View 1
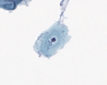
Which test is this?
Cervical cytology, Papanicolaou stain.
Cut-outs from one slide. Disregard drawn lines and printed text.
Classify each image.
This shows squamous cell(s) with a perinuclear halo.
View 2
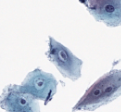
This shows squamous cell(s) with a perinuclear halo.
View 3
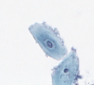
This shows squamous cell(s) with a perinuclear halo.
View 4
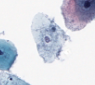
Interpretation: squamous cell(s) with a perinuclear halo.
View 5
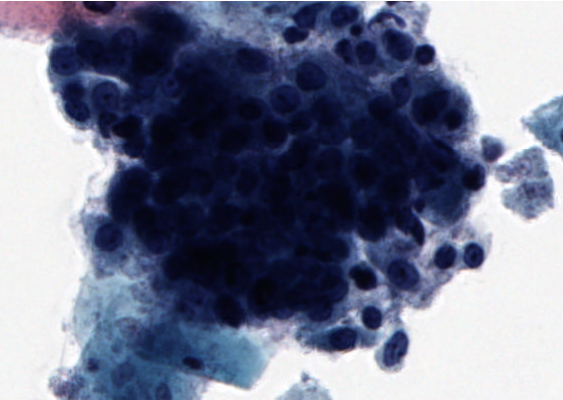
The finding here is endometrial cells.